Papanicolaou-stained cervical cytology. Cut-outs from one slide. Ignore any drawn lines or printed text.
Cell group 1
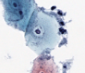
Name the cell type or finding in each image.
Squamous cell(s) with a perinuclear halo.
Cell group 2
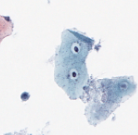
This shows squamous cell(s) with a perinuclear halo.